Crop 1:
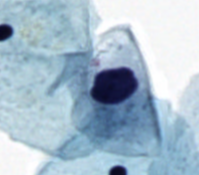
Cervical Pap test under the microscope.
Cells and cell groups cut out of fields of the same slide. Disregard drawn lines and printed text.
LSIL.
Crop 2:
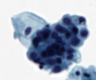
This shows parabasal cell(s).
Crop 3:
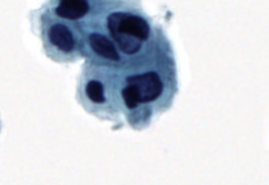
The finding here is high-grade squamous intraepithelial lesion (HSIL).
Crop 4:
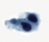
Seen here: ASC-H (category: epithelial cell abnormality, squamous).
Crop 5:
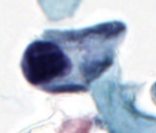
LSIL.
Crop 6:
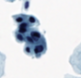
High-grade squamous intraepithelial lesion (HSIL). Category: epithelial cell abnormality, squamous.
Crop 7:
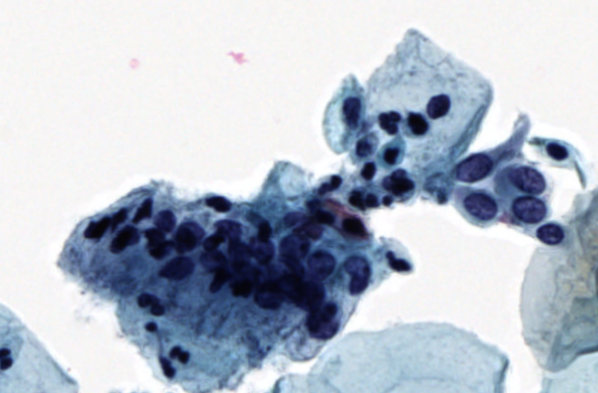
The finding here is endocervical cell(s).
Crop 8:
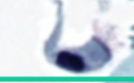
This shows endocervical cell(s).